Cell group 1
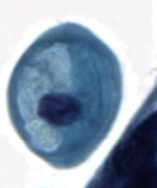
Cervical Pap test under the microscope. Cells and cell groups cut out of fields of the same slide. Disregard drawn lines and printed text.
{"finding": "squamous metaplasia", "category": "non-neoplastic finding"}
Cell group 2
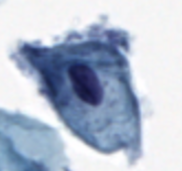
{"finding": "ASC-US", "category": "epithelial cell abnormality, squamous"}
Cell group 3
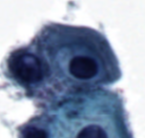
{"finding": "Gardnerella vaginalis", "category": "organism"}
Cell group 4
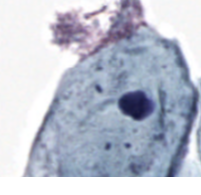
{"finding": "intermediate squamous cell(s)", "category": "normal cellular component"}
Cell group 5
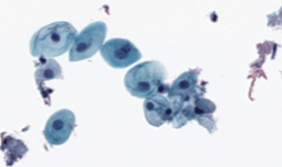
{"finding": "squamous metaplasia", "category": "non-neoplastic finding"}